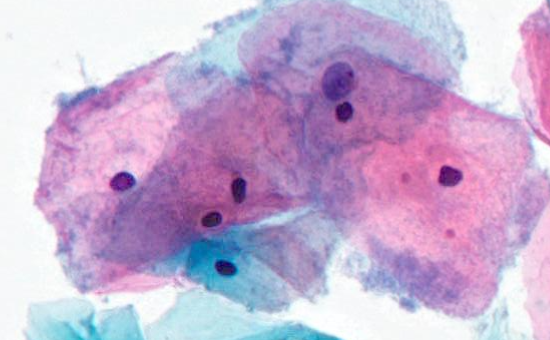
Cervical Pap test under the microscope.
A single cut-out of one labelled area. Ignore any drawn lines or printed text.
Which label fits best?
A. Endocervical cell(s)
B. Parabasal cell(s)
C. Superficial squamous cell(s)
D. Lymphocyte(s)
C. Superficial squamous cell(s)